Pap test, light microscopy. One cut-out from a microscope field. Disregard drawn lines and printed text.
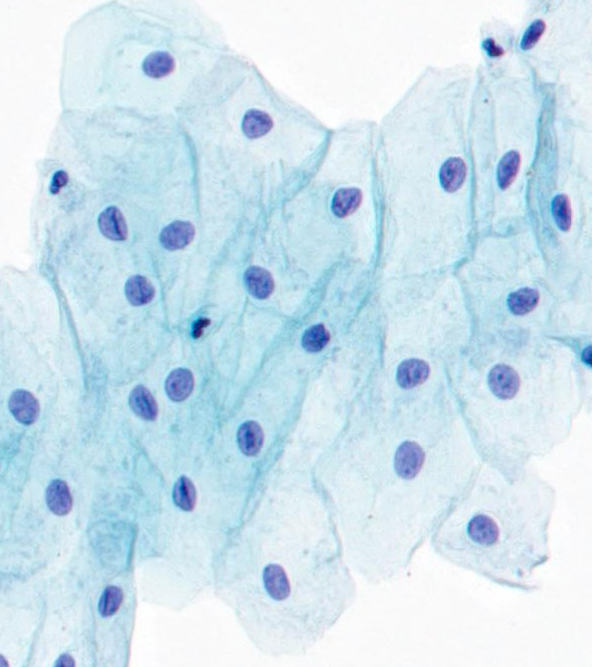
The finding here is intermediate squamous cell(s).